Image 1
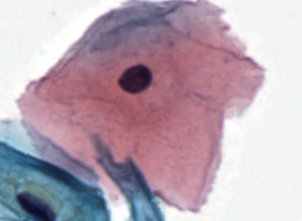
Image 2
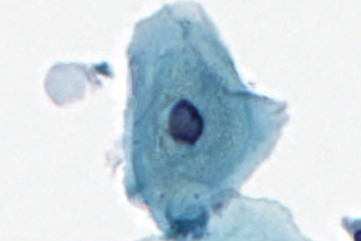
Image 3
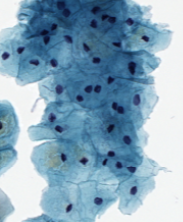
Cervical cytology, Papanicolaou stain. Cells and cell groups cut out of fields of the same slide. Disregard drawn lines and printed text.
{"image_1": "superficial squamous cell(s)", "image_2": "ASC-US", "image_3": "intermediate squamous cell(s)"}